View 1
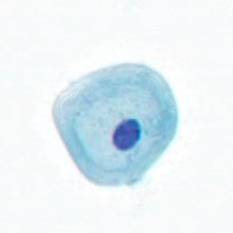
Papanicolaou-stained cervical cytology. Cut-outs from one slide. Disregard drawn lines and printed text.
Intermediate squamous cell(s).
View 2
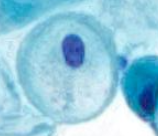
Seen here: parabasal cell(s) (category: normal cellular component).
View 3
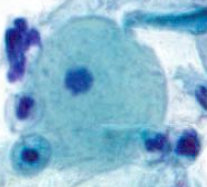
Intermediate squamous cell(s). Category: normal cellular component.
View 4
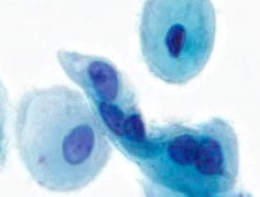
Read as squamous metaplasia.
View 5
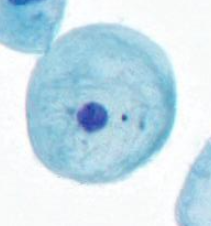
Read as intermediate squamous cell(s).
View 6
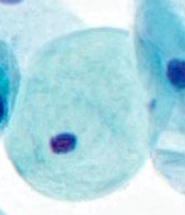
Superficial squamous cell(s). Category: normal cellular component.